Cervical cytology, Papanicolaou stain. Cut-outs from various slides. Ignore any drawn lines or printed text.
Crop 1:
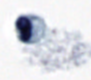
Read as polymorphonuclear neutrophil(s).
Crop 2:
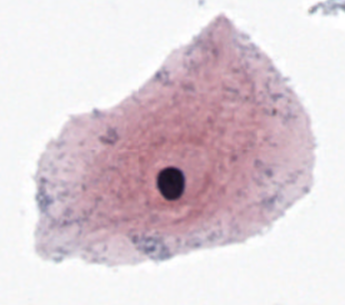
Interpretation: superficial squamous cell(s).